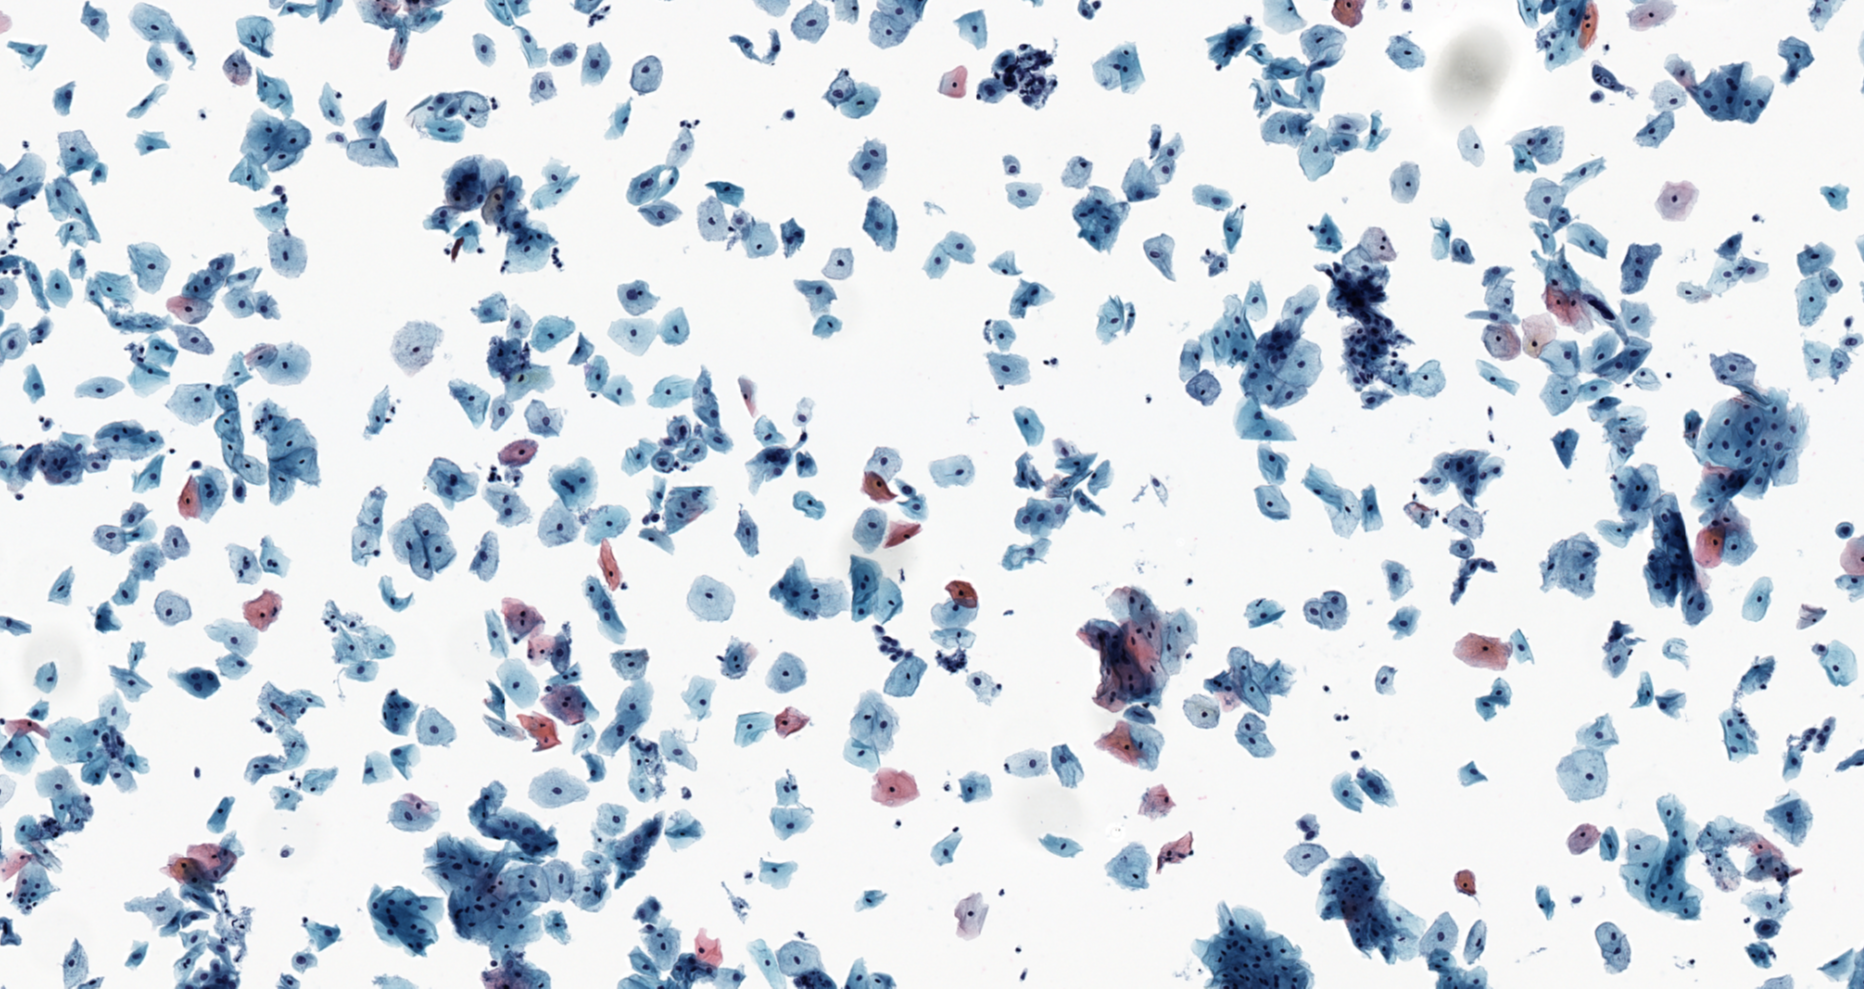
Gynecologic cytology (Pap test).
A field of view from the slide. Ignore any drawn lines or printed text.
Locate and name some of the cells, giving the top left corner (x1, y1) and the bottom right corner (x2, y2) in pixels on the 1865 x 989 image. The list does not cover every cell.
Intermediate squamous cell(s) at x1=347, y1=473, x2=467, y2=599
Intermediate squamous cell(s) at x1=624, y1=142, x2=812, y2=300
Intermediate squamous cell(s) at x1=1177, y1=283, x2=1348, y2=434